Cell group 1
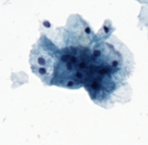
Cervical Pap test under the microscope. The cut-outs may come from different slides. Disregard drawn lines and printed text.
{"finding": "intermediate squamous cell(s)", "category": "normal cellular component"}
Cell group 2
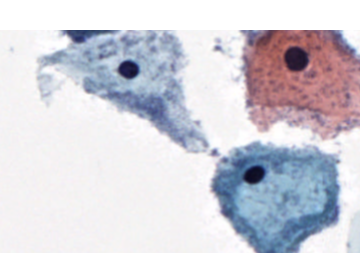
{"finding": "superficial squamous cell(s)", "category": "normal cellular component"}
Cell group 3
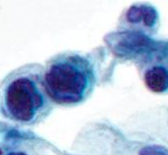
{"finding": "ASC-H", "category": "epithelial cell abnormality, squamous"}